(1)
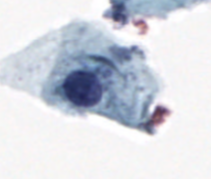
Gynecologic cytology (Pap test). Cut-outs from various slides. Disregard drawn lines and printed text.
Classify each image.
ASC-US.
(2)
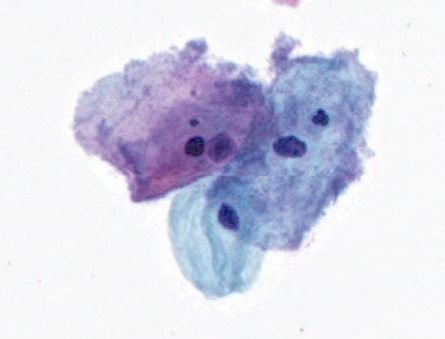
Shift in flora suggestive of bacterial vaginosis.
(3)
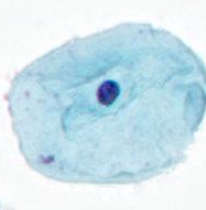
The finding here is intermediate squamous cell(s).
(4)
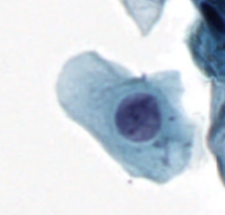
Read as squamous metaplasia.
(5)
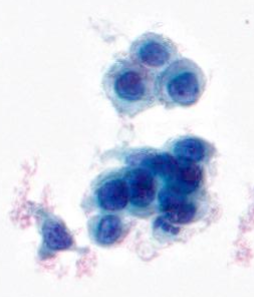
This shows high-grade squamous intraepithelial lesion (HSIL).
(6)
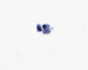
Read as neutrophil(s).